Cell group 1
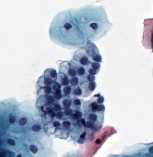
Gynecologic cytology (Pap test).
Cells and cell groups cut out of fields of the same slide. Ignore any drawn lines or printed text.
Endocervical glandular cell(s).
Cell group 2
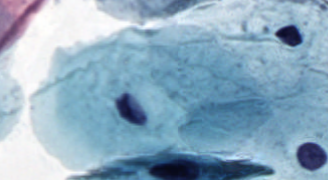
Intermediate squamous cell(s). Category: normal cellular component.
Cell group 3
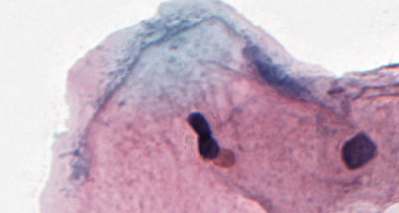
Seen here: superficial squamous cell(s) (category: normal cellular component).
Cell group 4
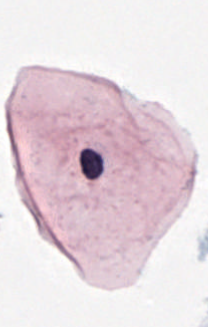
This shows superficial squamous cell(s).
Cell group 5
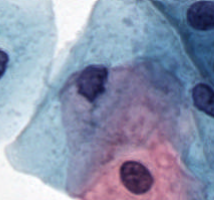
Read as intermediate squamous cell(s).
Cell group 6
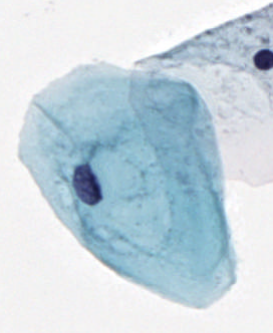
Interpretation: intermediate squamous cell(s).